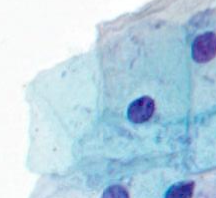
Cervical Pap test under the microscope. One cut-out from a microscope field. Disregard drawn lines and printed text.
Finding: intermediate squamous cell(s)
Category: normal cellular component